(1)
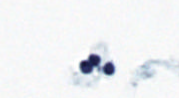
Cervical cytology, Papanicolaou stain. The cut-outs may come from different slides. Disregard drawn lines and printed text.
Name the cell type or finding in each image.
Interpretation: polymorphonuclear neutrophil(s).
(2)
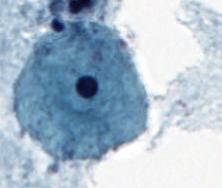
Superficial squamous cell(s). Category: normal cellular component.
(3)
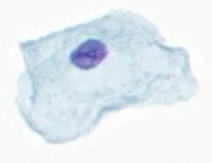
Seen here: intermediate squamous cell(s) (category: normal cellular component).
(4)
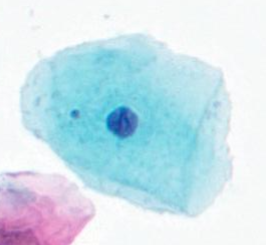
Read as intermediate squamous cell(s).